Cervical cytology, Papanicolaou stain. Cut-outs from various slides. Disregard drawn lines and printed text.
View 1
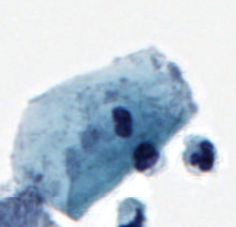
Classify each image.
This shows superficial squamous cell(s).
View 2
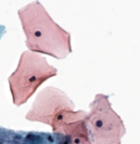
The finding here is superficial squamous cell(s).
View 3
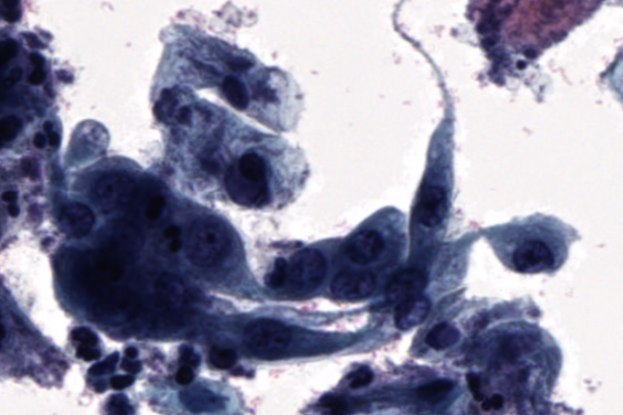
Read as squamous metaplasia.